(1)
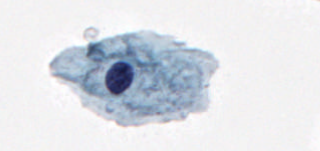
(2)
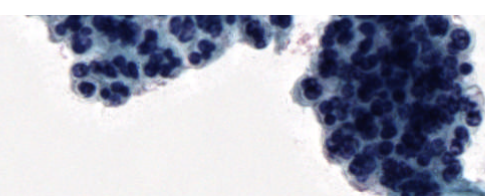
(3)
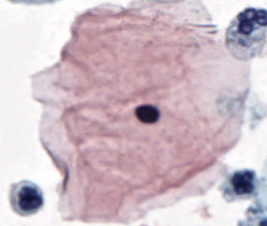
Cervical cytology, Papanicolaou stain.
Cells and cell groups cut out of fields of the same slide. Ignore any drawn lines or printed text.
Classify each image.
Image 1: squamous cell(s) with repair
Image 2: polymorphonuclear neutrophil(s)
Image 3: superficial squamous cell(s)